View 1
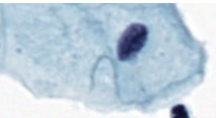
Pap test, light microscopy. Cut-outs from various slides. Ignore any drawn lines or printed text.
Superficial squamous cell(s). Category: normal cellular component.
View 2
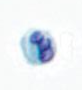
This shows neutrophil(s).
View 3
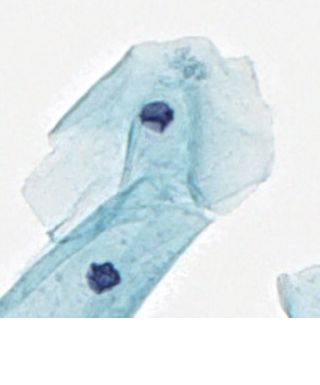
Intermediate squamous cell(s). Category: normal cellular component.
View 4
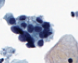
Seen here: HSIL (category: epithelial cell abnormality, squamous).
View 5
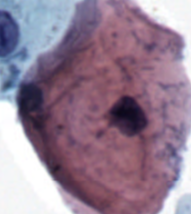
Superficial squamous cell(s). Category: normal cellular component.
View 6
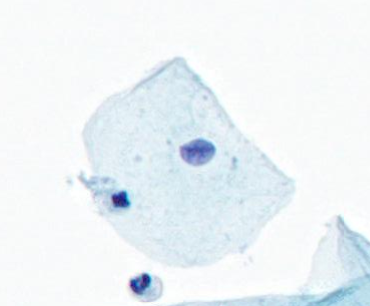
The finding here is intermediate squamous cell(s).
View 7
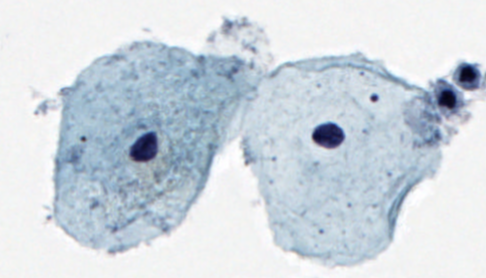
Seen here: superficial squamous cell(s) (category: normal cellular component).
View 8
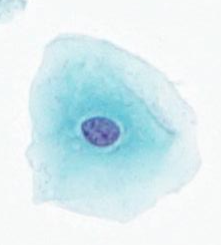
Intermediate squamous cell(s).